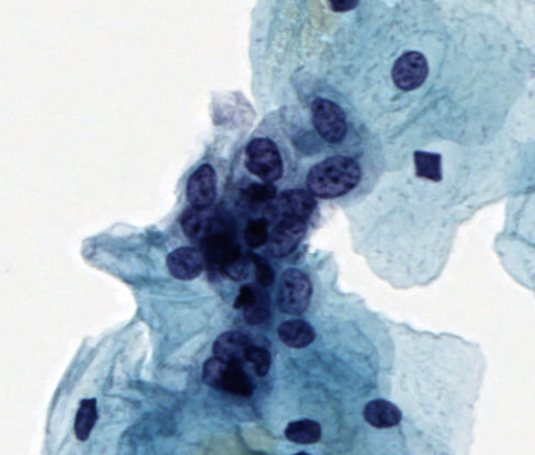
Cervical Pap test under the microscope.
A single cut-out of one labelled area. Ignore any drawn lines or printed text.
{"finding": "ASC-US", "category": "epithelial cell abnormality, squamous"}